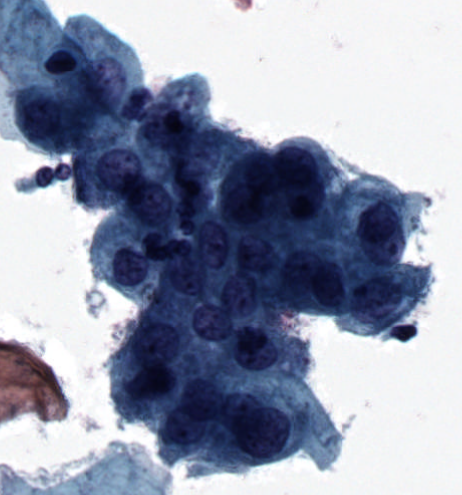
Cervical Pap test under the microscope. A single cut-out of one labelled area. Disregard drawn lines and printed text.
{"finding": "ASC-H", "category": "epithelial cell abnormality, squamous"}